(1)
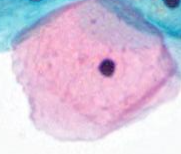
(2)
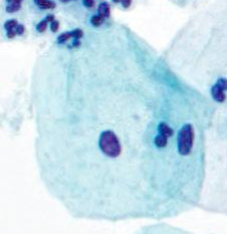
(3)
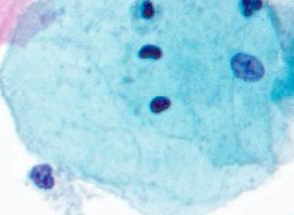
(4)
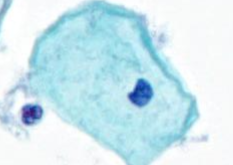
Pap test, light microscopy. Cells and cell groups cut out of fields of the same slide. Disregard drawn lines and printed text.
Image 1: superficial squamous cell(s)
Image 2: superficial squamous cell(s)
Image 3: superficial squamous cell(s)
Image 4: intermediate squamous cell(s)